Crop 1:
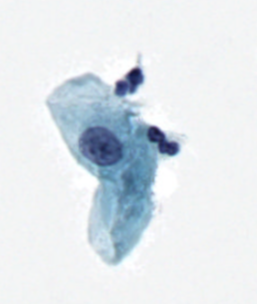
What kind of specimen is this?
Cervical Pap test under the microscope.
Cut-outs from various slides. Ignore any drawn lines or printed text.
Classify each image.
Interpretation: intermediate squamous cell(s).
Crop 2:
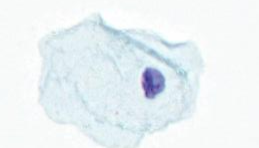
Intermediate squamous cell(s).
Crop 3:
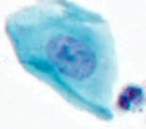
Interpretation: intermediate squamous cell(s).
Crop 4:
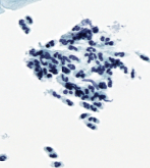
Read as neutrophil(s).
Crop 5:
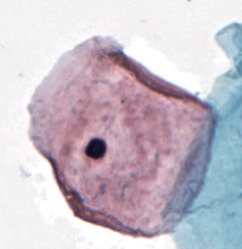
The finding here is superficial squamous cell(s).